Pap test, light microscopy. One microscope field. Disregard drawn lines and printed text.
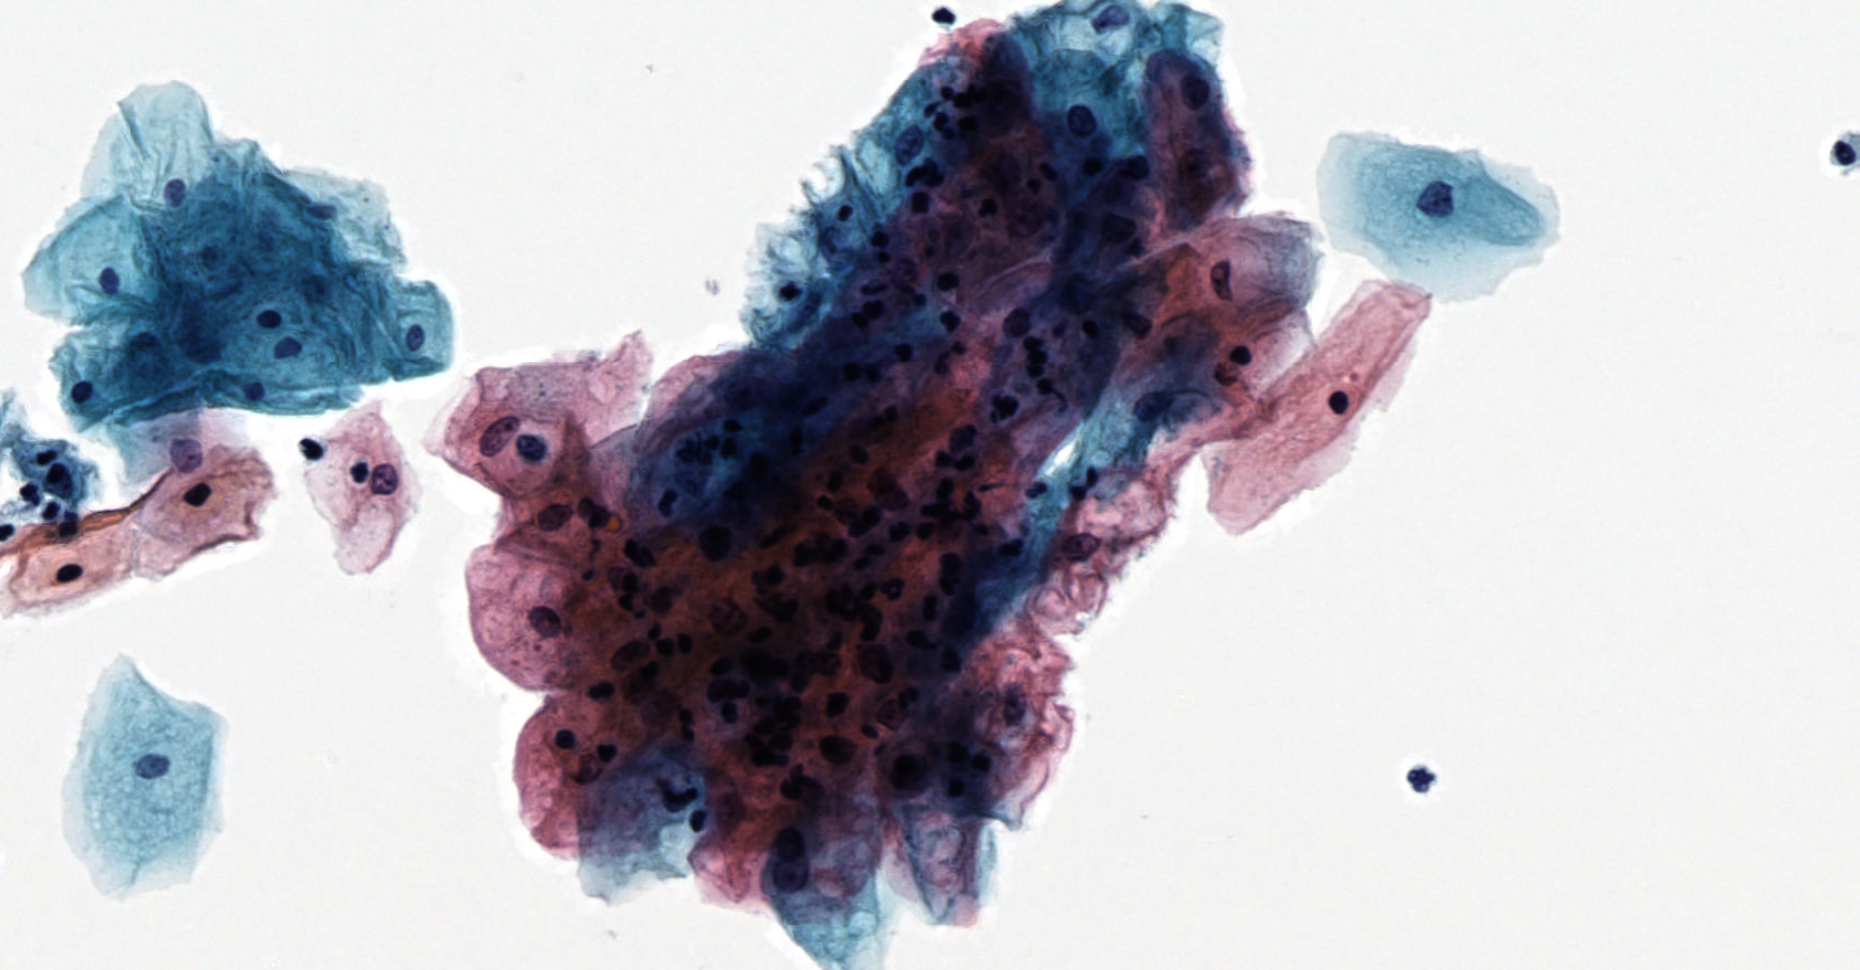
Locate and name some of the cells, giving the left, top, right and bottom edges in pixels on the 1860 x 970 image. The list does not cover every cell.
Intermediate squamous cell(s) at left=9, top=660, right=289, bottom=916
Intermediate squamous cell(s) at left=38, top=74, right=271, bottom=287
Intermediate squamous cell(s) at left=1314, top=72, right=1557, bottom=339